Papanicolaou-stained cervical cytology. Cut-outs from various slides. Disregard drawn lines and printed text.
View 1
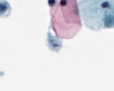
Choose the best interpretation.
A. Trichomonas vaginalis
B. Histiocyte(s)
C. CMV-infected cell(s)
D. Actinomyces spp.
A. Trichomonas vaginalis
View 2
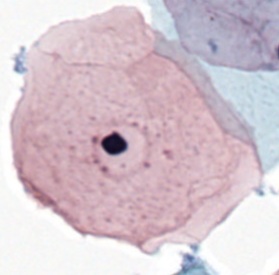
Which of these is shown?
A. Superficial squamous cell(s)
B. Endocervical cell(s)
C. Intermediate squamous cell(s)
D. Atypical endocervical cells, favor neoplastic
A. Superficial squamous cell(s)
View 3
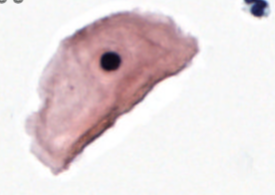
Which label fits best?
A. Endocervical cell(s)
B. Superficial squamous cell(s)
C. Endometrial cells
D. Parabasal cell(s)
B. Superficial squamous cell(s)